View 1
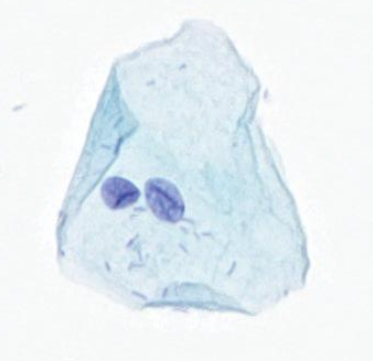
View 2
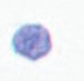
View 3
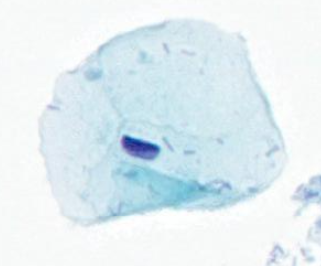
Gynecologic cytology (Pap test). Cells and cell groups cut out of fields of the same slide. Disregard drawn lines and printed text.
View 1: intermediate squamous cell(s)
View 2: lymphocyte(s)
View 3: superficial squamous cell(s)